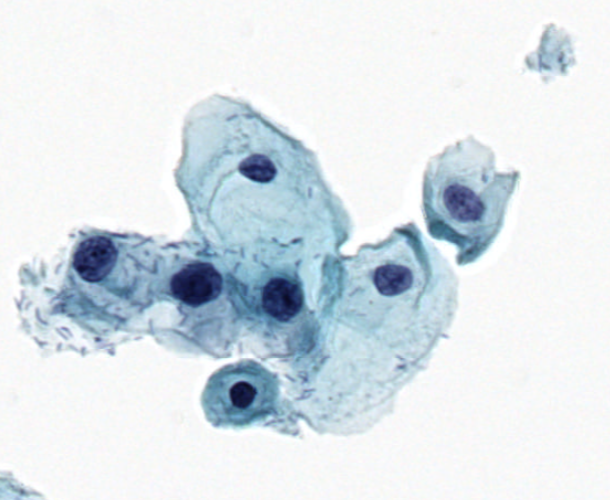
Pap test, light microscopy.
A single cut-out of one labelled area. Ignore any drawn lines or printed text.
The finding here is LSIL.